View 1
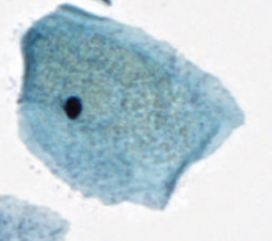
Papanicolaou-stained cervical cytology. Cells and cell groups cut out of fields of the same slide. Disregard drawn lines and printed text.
Superficial squamous cell(s). Category: normal cellular component.
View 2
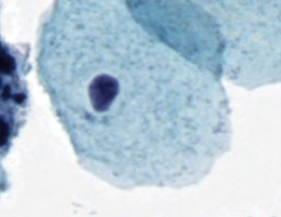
Interpretation: intermediate squamous cell(s).
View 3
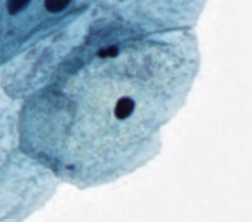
Superficial squamous cell(s).
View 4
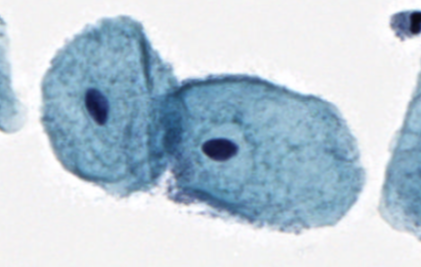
The finding here is intermediate squamous cell(s).